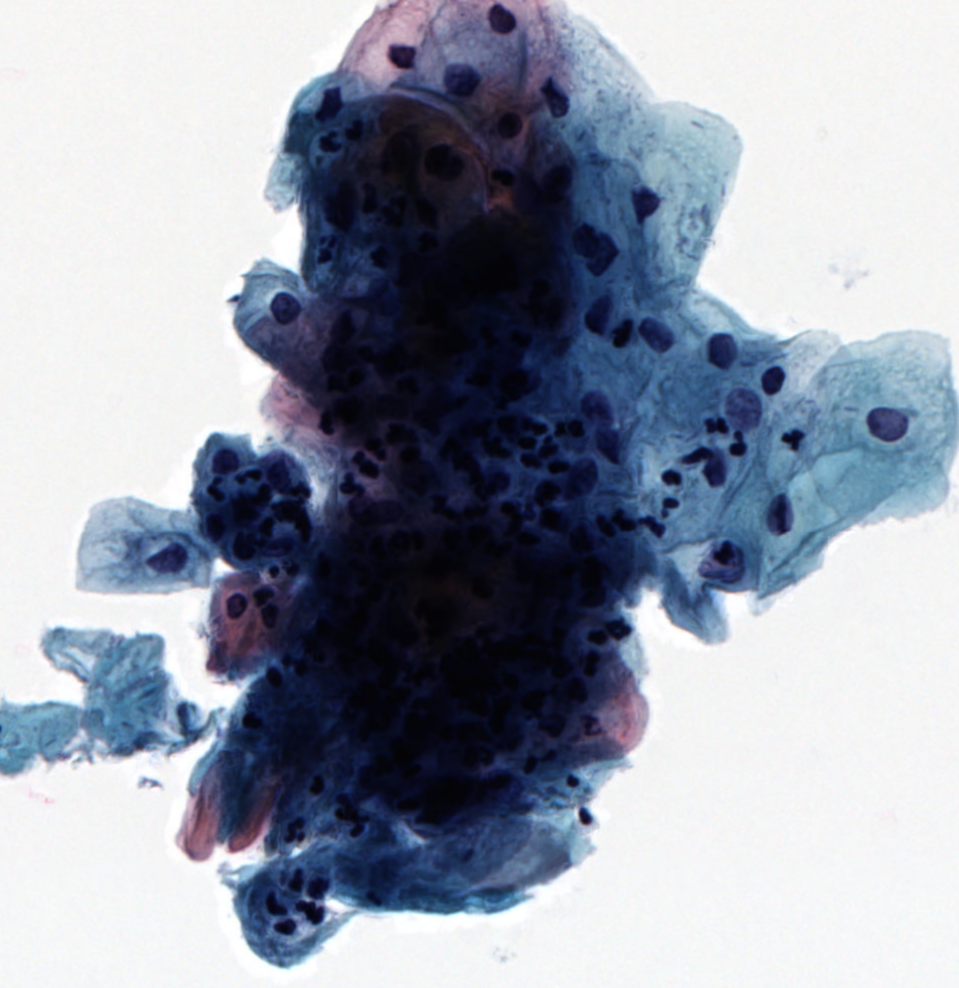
Pap test, light microscopy.
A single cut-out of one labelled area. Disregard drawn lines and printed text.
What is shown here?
Interpretation: atypical squamous cells of undetermined significance (ASC-US).